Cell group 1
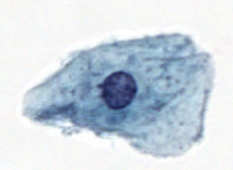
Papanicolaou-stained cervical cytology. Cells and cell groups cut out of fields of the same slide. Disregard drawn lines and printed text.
Finding: intermediate squamous cell(s)
Category: normal cellular component
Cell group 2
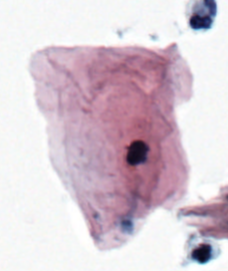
Finding: superficial squamous cell(s)
Category: normal cellular component
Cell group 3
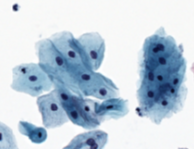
Finding: intermediate squamous cell(s)
Category: normal cellular component
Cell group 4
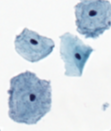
Finding: superficial squamous cell(s)
Category: normal cellular component
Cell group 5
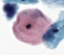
Finding: superficial squamous cell(s)
Category: normal cellular component
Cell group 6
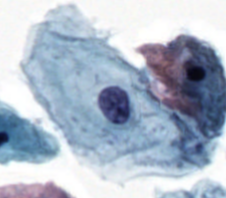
Finding: intermediate squamous cell(s)
Category: normal cellular component